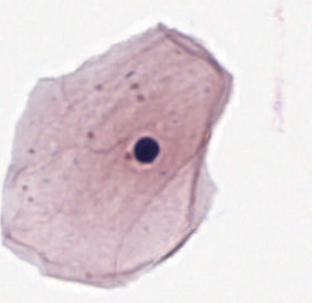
Pap test, light microscopy.
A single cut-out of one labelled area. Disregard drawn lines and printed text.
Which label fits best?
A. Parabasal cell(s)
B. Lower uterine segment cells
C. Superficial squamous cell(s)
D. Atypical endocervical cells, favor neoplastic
C. Superficial squamous cell(s)